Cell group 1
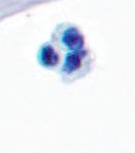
Gynecologic cytology (Pap test).
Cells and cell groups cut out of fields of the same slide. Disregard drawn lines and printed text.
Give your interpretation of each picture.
The finding here is neutrophil(s).
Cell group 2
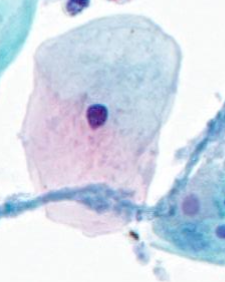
Interpretation: superficial squamous cell(s).
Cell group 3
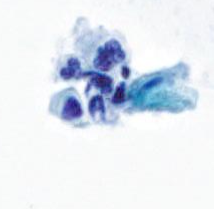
This shows neutrophil(s).
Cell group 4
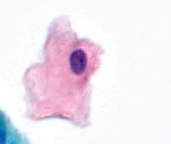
The finding here is keratotic change.
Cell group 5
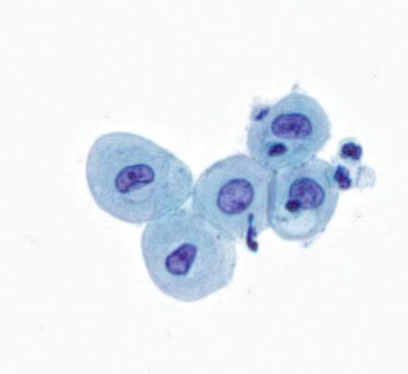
Parabasal cell(s).
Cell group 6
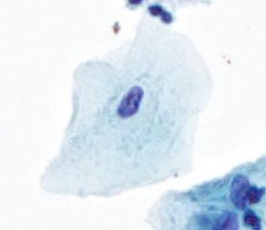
This shows intermediate squamous cell(s).
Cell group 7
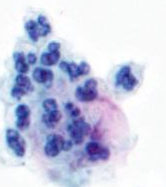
Neutrophil(s).
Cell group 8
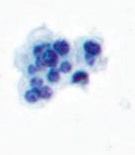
The finding here is neutrophil(s).